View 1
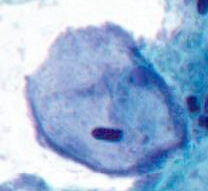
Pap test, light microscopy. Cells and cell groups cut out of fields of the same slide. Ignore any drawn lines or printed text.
{"finding": "Gardnerella vaginalis", "category": "organism"}
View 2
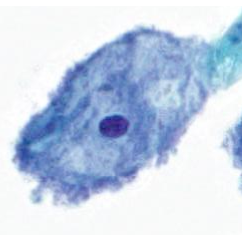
{"finding": "Gardnerella vaginalis", "category": "organism"}
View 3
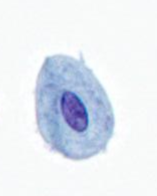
{"finding": "squamous metaplasia", "category": "non-neoplastic finding"}
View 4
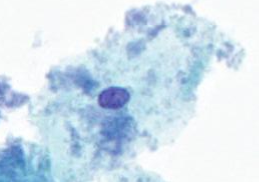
{"finding": "Gardnerella vaginalis", "category": "organism"}
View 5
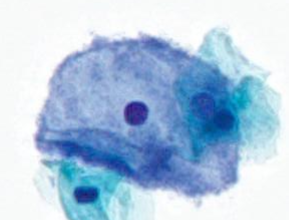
{"finding": "Gardnerella vaginalis", "category": "organism"}
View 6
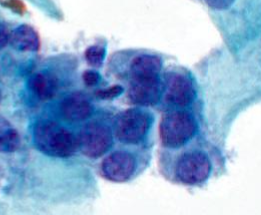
{"finding": "endocervical cell(s)", "category": "normal cellular component"}